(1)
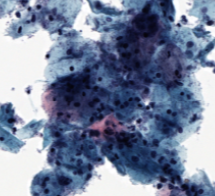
Papanicolaou-stained cervical cytology.
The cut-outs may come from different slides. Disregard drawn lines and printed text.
Finding: Gardnerella vaginalis (shift in flora suggestive of bacterial vaginosis)
Category: organism
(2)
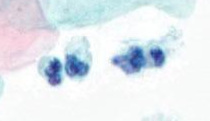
Finding: polymorphonuclear neutrophil(s)
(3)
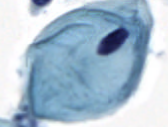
Finding: intermediate squamous cell(s)
Category: normal cellular component
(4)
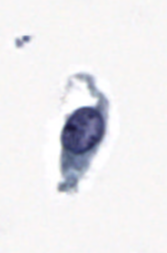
Finding: endocervical cell(s)
Category: normal cellular component
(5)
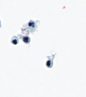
Finding: polymorphonuclear neutrophil(s)
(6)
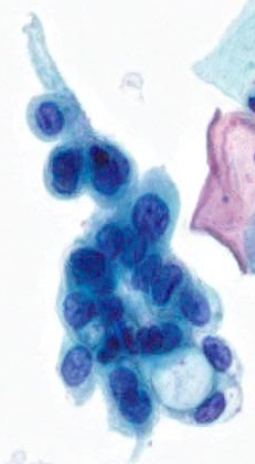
Finding: ASC-H
Category: epithelial cell abnormality, squamous
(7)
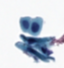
Finding: squamous metaplasia
Category: non-neoplastic finding
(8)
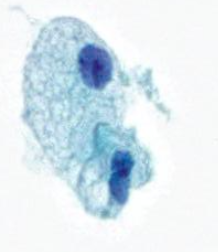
Finding: squamous metaplasia
Category: non-neoplastic finding